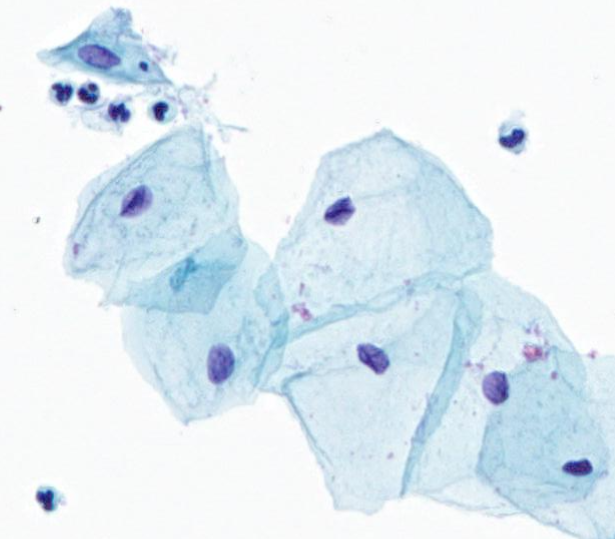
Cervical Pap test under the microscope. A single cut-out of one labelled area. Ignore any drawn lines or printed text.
The finding here is intermediate squamous cell(s).